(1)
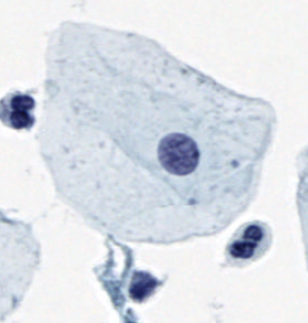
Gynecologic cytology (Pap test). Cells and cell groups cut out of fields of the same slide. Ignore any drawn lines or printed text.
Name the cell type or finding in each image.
Read as intermediate squamous cell(s).
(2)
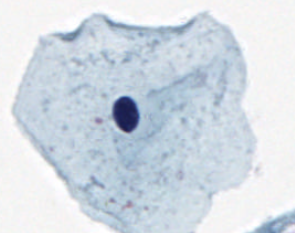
Intermediate squamous cell(s).
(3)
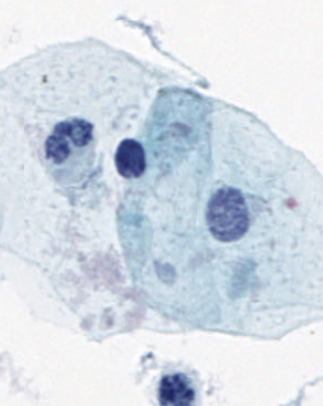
The finding here is intermediate squamous cell(s).
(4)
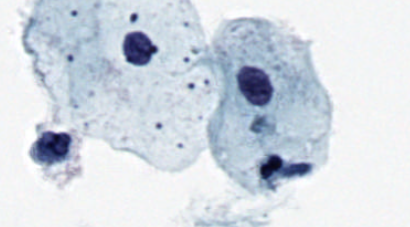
Seen here: intermediate squamous cell(s) (category: normal cellular component).